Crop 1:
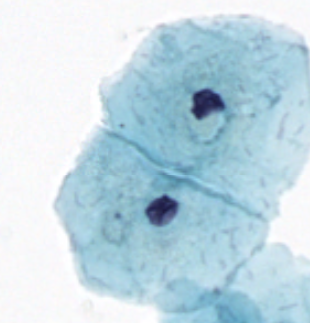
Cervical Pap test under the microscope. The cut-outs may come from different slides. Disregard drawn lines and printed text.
Finding: intermediate squamous cell(s)
Category: normal cellular component
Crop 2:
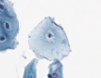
Finding: squamous cell(s) with a perinuclear halo
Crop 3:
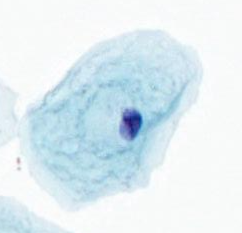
Finding: intermediate squamous cell(s)
Category: normal cellular component
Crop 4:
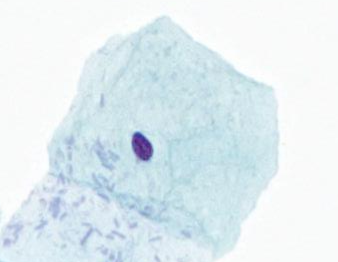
Finding: superficial squamous cell(s)
Category: normal cellular component
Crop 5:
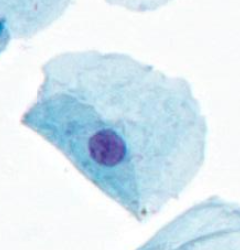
Finding: intermediate squamous cell(s)
Category: normal cellular component
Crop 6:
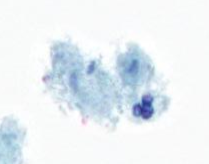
Finding: Trichomonas vaginalis
Category: organism